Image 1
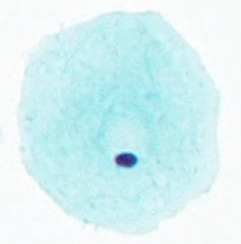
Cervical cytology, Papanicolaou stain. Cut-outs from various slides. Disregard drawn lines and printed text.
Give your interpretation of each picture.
Interpretation: superficial squamous cell(s).
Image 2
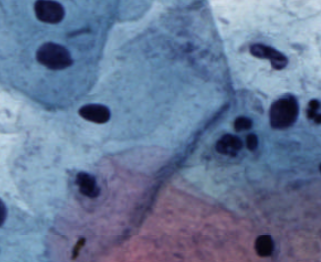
Read as superficial squamous cell(s).
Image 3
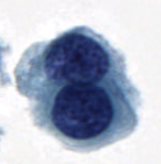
Atypical squamous cells of undetermined significance (ASC-US). Category: epithelial cell abnormality, squamous.